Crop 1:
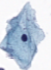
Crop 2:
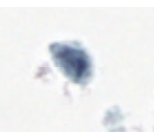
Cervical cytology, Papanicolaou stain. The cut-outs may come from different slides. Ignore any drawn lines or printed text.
{"crop_1": "superficial squamous cell(s)", "crop_2": "Trichomonas vaginalis"}